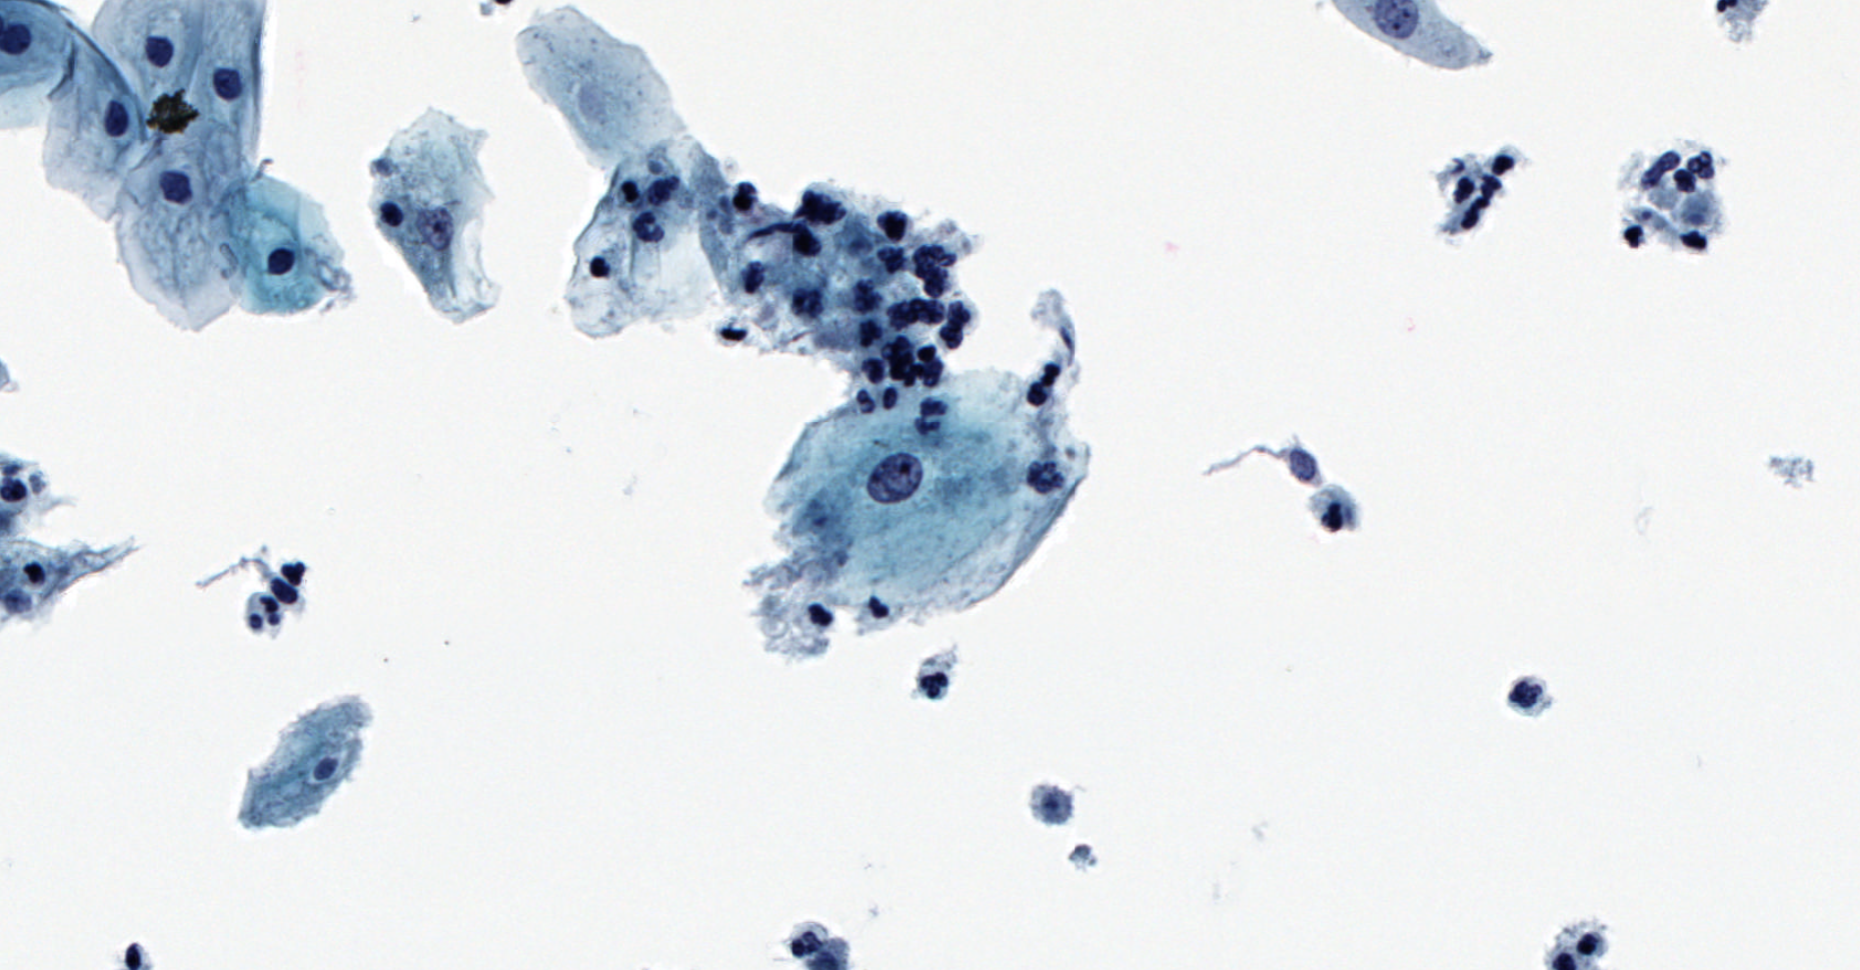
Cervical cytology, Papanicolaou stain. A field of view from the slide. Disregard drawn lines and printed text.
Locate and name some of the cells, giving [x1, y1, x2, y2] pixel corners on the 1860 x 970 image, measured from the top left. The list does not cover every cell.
1. Intermediate squamous cell(s): [0, 0, 400, 346]
2. Gardnerella vaginalis: [680, 302, 1222, 668]
3. Squamous metaplasia: [1278, 0, 1552, 130]